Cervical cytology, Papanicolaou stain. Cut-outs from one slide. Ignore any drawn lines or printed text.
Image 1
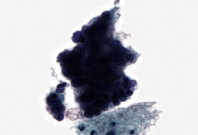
Read as HSIL.
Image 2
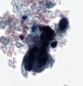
Read as HSIL.
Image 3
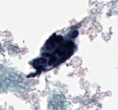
HSIL. Category: epithelial cell abnormality, squamous.
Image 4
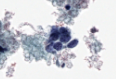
Read as HSIL.
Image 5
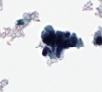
This shows HSIL.